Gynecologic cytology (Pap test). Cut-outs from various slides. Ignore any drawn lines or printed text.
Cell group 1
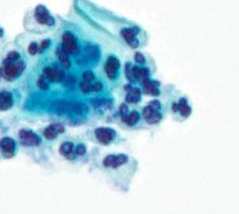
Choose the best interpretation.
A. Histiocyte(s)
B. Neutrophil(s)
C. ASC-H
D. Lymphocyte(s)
B. Neutrophil(s)
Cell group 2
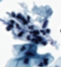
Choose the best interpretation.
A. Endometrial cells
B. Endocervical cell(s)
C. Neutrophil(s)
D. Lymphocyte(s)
C. Neutrophil(s)
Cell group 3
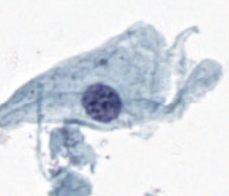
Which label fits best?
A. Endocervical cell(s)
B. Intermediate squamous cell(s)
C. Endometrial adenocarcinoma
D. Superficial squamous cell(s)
B. Intermediate squamous cell(s)